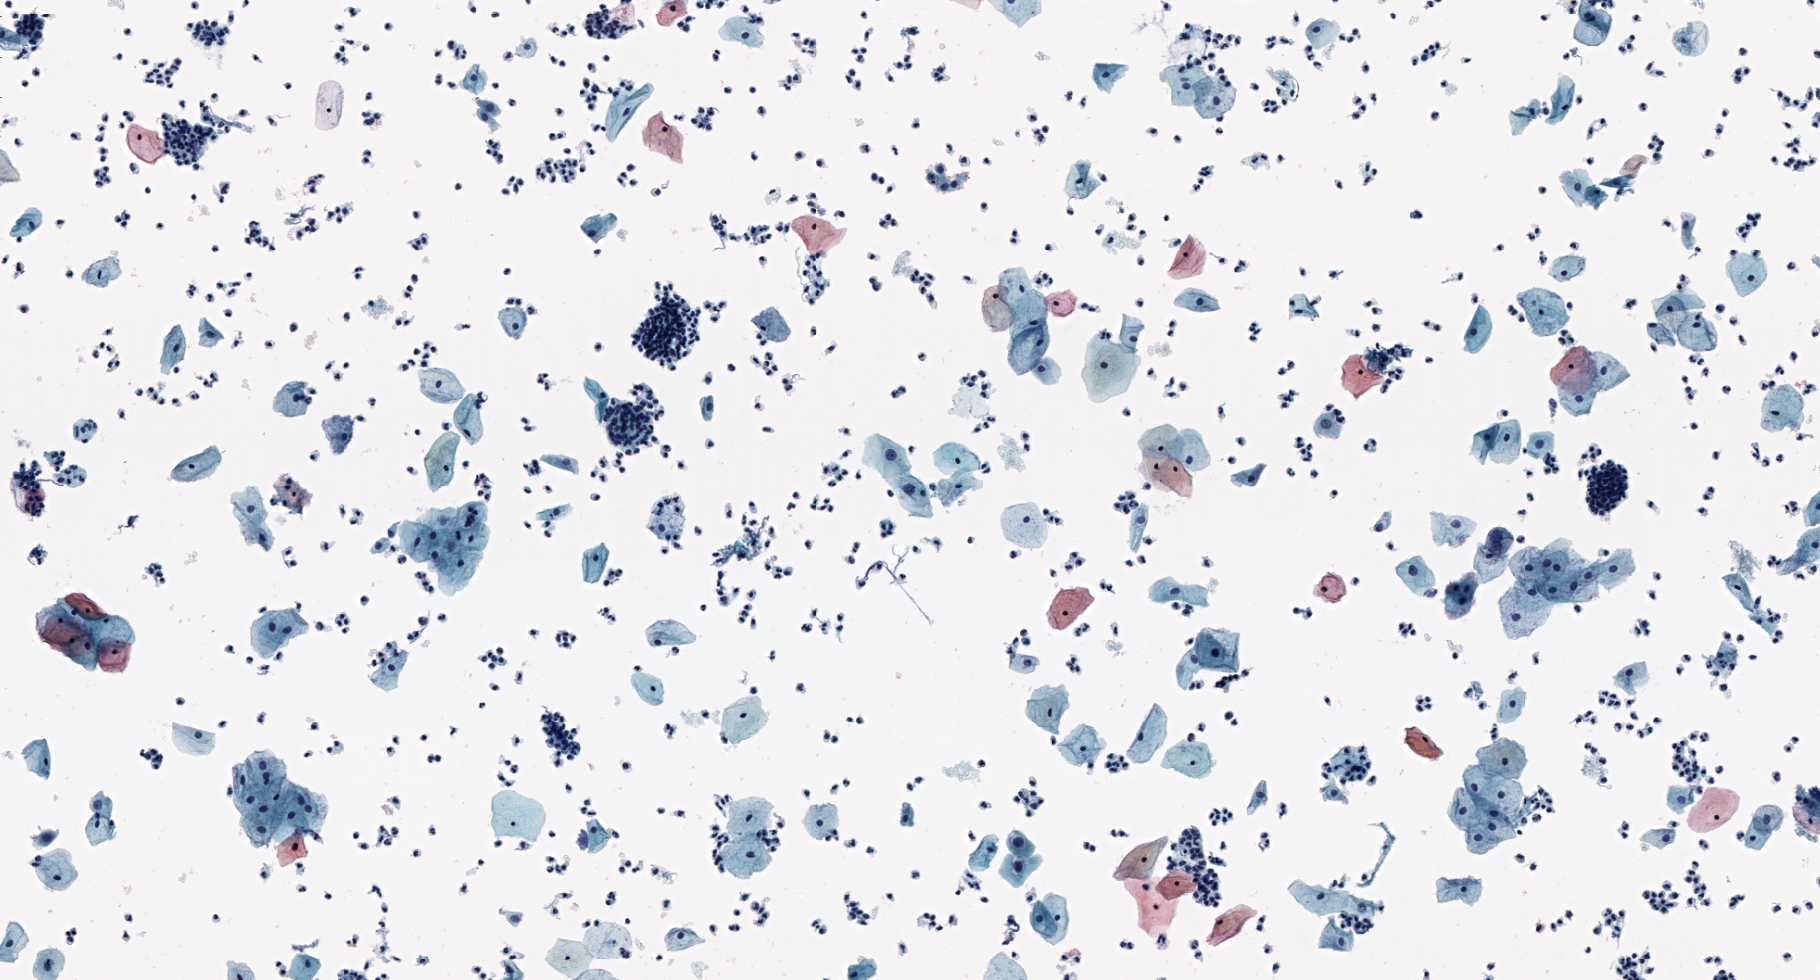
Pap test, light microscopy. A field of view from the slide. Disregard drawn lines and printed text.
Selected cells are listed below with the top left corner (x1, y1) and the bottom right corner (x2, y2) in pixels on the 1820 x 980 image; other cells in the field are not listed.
- x1=724, y1=686, x2=775, y2=757: intermediate squamous cell(s)